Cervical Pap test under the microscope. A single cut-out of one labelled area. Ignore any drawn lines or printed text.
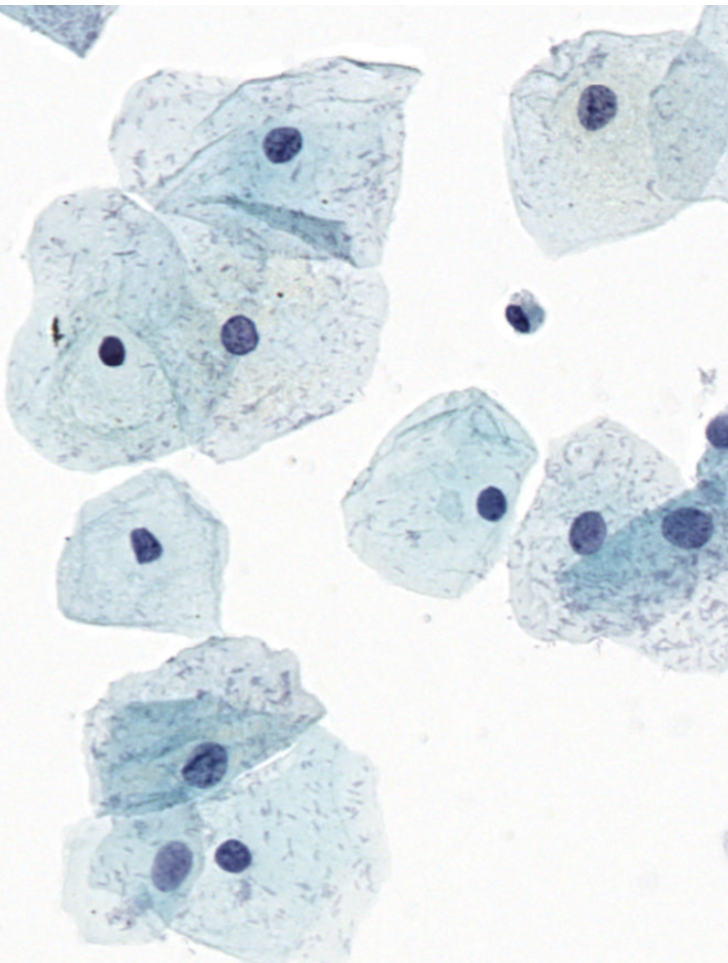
{"finding": "intermediate squamous cell(s)", "category": "normal cellular component"}